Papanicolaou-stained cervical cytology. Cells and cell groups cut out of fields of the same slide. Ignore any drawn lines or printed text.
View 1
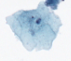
This shows superficial squamous cell(s).
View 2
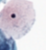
Read as superficial squamous cell(s).
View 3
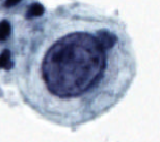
High-grade squamous intraepithelial lesion (HSIL).
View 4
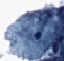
Seen here: shift in flora suggestive of bacterial vaginosis (category: organism).
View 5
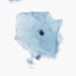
The finding here is superficial squamous cell(s).